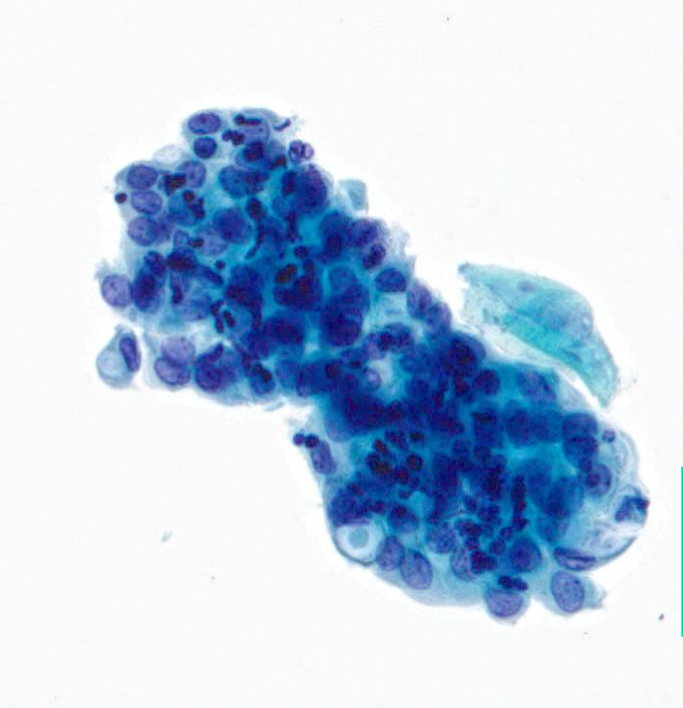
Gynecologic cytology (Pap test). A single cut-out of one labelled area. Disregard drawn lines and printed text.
{"finding": "endocervical cell(s)", "category": "normal cellular component"}